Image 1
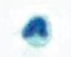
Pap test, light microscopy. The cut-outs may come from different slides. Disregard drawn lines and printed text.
This shows neutrophil(s).
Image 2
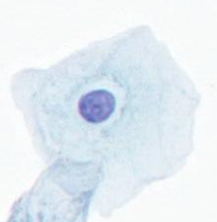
Intermediate squamous cell(s). Category: normal cellular component.
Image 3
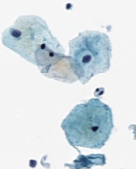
Intermediate squamous cell(s). Category: normal cellular component.
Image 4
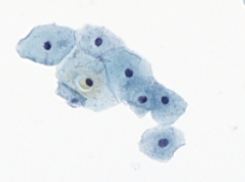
Interpretation: intermediate squamous cell(s).
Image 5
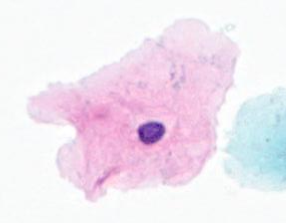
Superficial squamous cell(s). Category: normal cellular component.